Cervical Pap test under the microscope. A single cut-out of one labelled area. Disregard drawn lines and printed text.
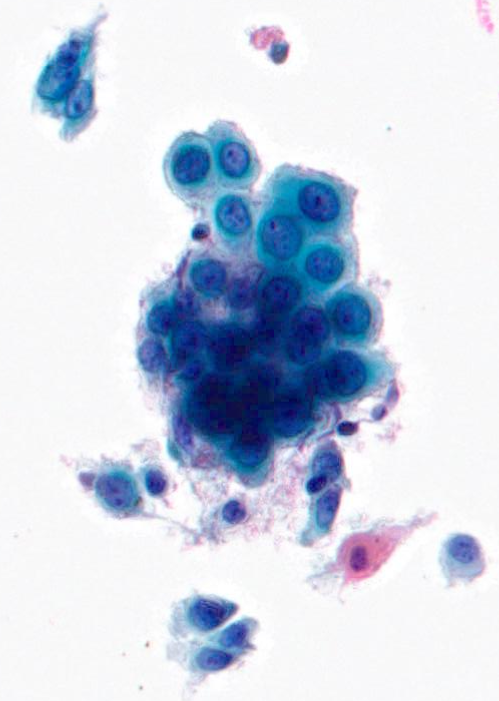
High-grade squamous intraepithelial lesion (HSIL). Category: epithelial cell abnormality, squamous.